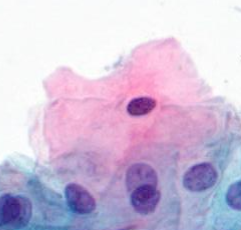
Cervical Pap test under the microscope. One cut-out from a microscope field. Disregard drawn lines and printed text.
Interpretation: superficial squamous cell(s).